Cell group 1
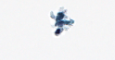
Pap test, light microscopy.
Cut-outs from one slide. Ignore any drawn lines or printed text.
Finding: polymorphonuclear neutrophil(s)
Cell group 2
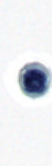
Finding: polymorphonuclear neutrophil(s)
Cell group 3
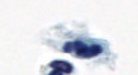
Finding: polymorphonuclear neutrophil(s)